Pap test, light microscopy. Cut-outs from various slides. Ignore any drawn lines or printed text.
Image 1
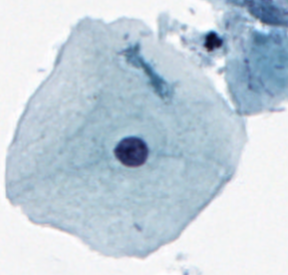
Seen here: intermediate squamous cell(s) (category: normal cellular component).
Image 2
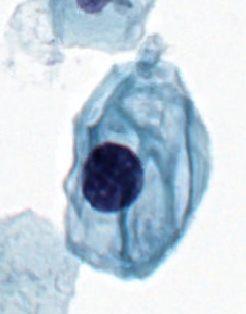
Interpretation: LSIL.